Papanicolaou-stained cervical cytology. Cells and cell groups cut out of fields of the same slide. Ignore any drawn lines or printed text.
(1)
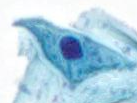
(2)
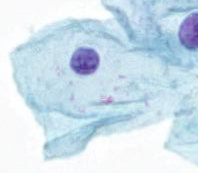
Image 1: squamous metaplasia
Image 2: intermediate squamous cell(s)